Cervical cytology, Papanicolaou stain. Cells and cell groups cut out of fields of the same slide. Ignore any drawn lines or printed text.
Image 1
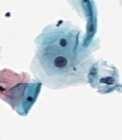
{"finding": "intermediate squamous cell(s)", "category": "normal cellular component"}
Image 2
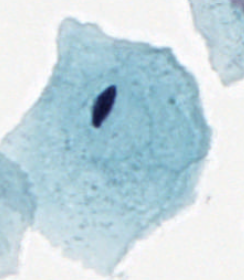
{"finding": "superficial squamous cell(s)", "category": "normal cellular component"}
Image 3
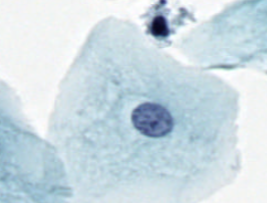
{"finding": "intermediate squamous cell(s)", "category": "normal cellular component"}
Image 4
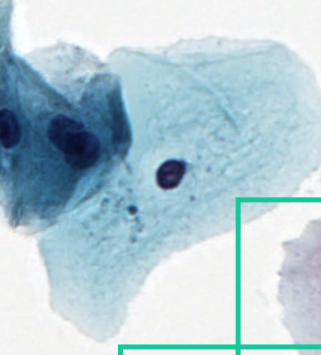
{"finding": "intermediate squamous cell(s)", "category": "normal cellular component"}